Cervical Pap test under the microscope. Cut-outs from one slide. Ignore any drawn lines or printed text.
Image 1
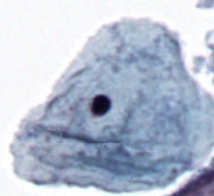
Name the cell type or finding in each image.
Superficial squamous cell(s). Category: normal cellular component.
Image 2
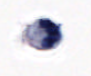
This shows neutrophil(s).
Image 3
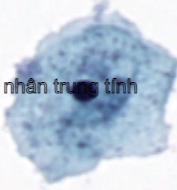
Superficial squamous cell(s).
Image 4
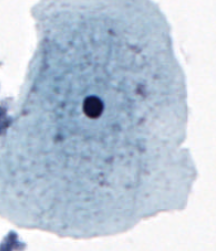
Superficial squamous cell(s). Category: normal cellular component.
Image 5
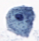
This shows intermediate squamous cell(s).